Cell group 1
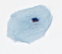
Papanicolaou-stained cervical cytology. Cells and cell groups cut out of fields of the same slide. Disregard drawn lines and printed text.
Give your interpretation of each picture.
This shows intermediate squamous cell(s).
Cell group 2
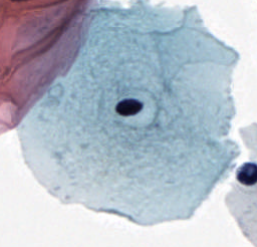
Intermediate squamous cell(s). Category: normal cellular component.
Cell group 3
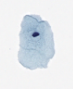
Intermediate squamous cell(s). Category: normal cellular component.
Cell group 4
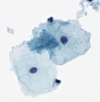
The finding here is intermediate squamous cell(s).